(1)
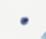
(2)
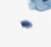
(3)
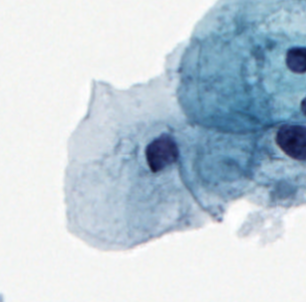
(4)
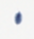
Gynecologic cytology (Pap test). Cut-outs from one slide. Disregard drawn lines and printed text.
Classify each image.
Image 1: Trichomonas vaginalis
Image 2: Trichomonas vaginalis
Image 3: intermediate squamous cell(s)
Image 4: Trichomonas vaginalis